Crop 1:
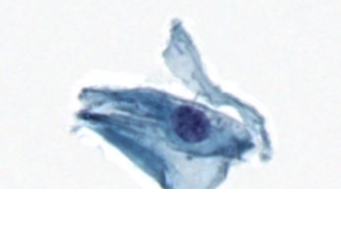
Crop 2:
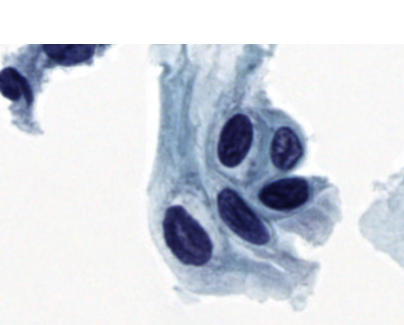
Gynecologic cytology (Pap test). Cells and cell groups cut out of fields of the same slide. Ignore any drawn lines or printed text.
Crop 1: intermediate squamous cell(s)
Crop 2: ASC-H